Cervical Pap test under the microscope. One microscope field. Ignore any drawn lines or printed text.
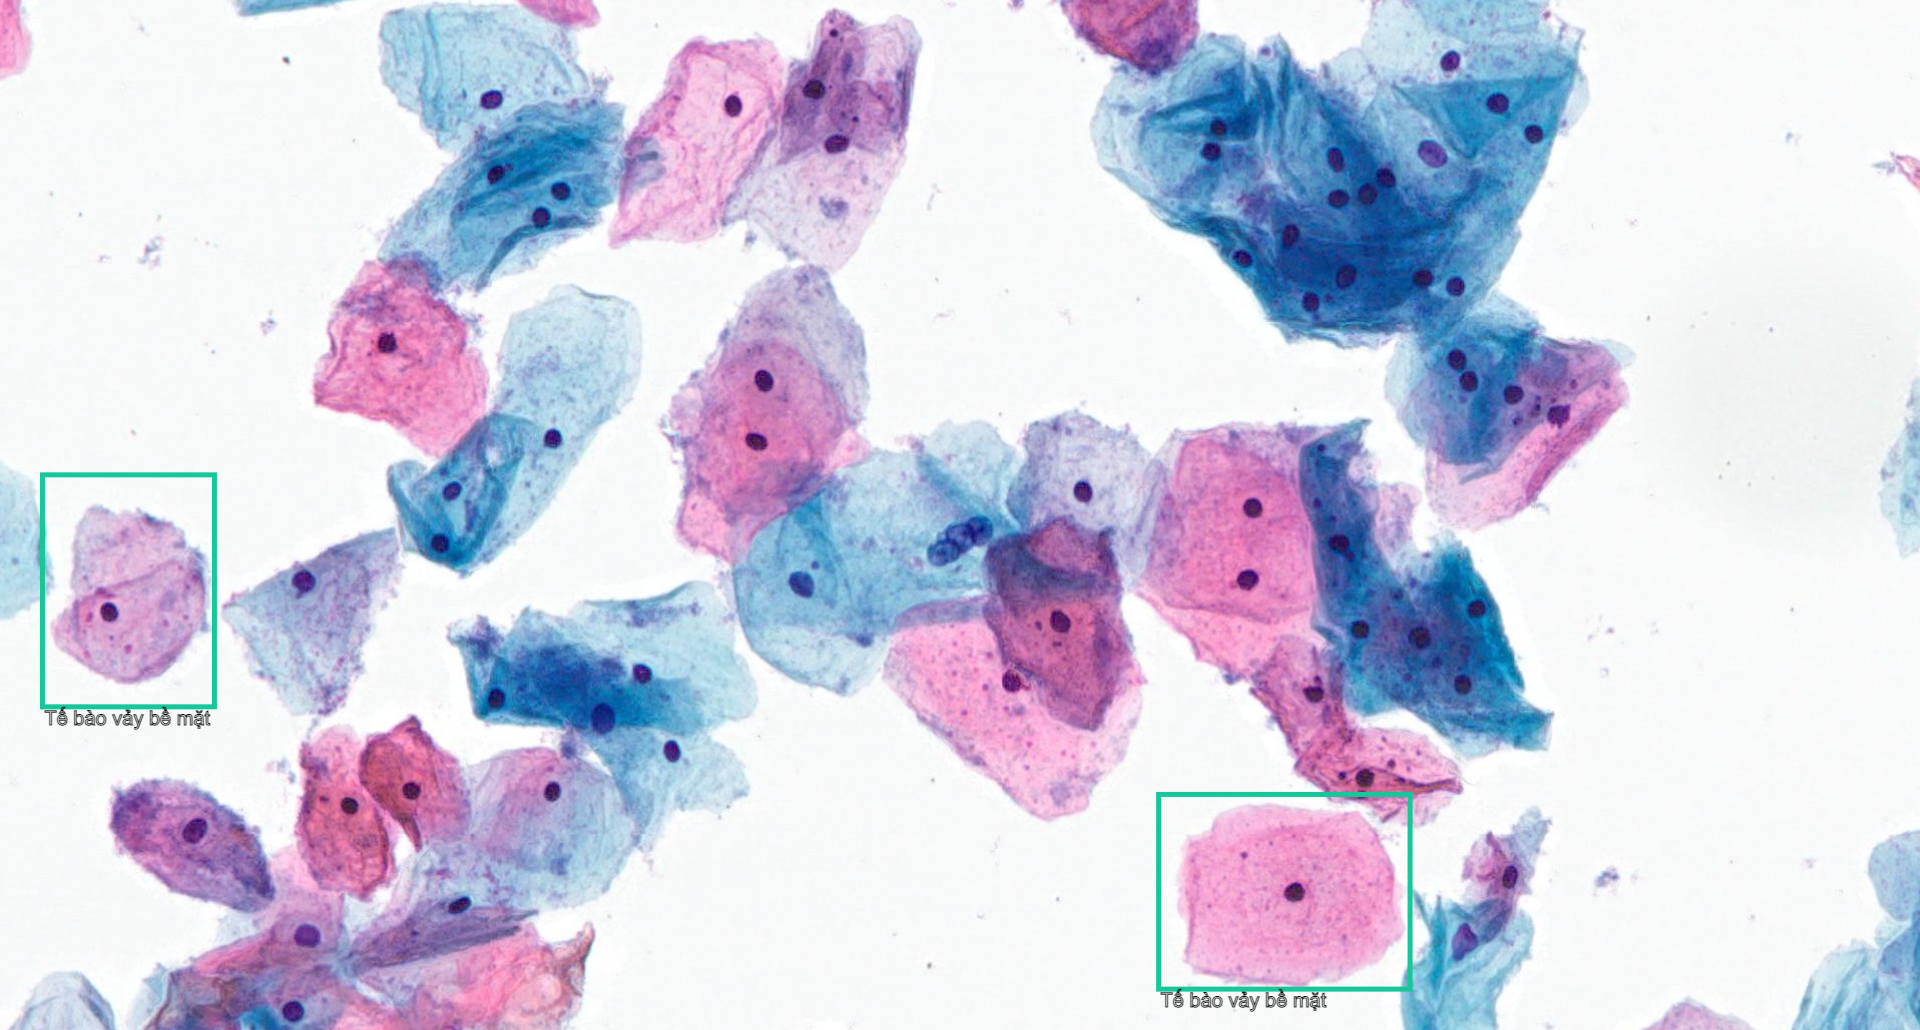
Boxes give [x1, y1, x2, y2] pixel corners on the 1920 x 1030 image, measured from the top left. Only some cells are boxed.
- [42, 475, 214, 707]: superficial squamous cell(s)
- [90, 754, 296, 932]: shift in flora suggestive of bacterial vaginosis
- [305, 235, 495, 460]: superficial squamous cell(s)
- [1159, 794, 1410, 989]: superficial squamous cell(s)